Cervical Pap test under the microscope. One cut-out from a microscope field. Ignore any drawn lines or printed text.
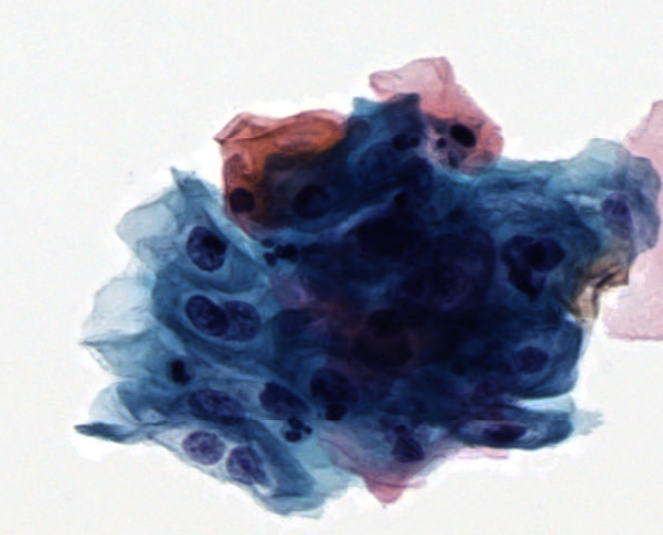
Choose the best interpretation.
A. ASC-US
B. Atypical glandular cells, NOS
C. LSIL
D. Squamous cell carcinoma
C. LSIL